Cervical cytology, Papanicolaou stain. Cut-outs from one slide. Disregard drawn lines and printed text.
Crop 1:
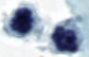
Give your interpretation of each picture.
The finding here is polymorphonuclear neutrophil(s).
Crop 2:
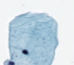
Superficial squamous cell(s).